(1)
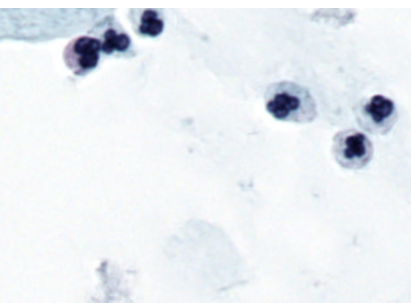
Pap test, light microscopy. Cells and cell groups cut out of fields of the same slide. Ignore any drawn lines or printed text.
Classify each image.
Read as neutrophil(s).
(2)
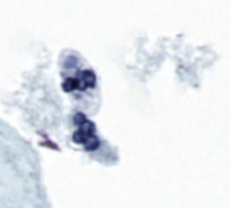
Neutrophil(s).